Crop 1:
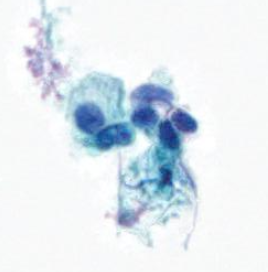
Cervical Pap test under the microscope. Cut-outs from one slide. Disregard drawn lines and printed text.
Finding: squamous metaplasia
Category: non-neoplastic finding
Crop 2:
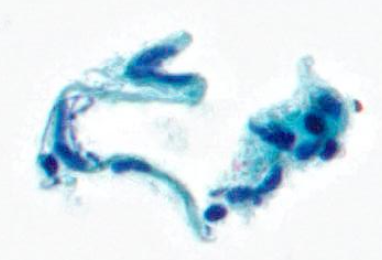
Finding: squamous metaplasia
Category: non-neoplastic finding
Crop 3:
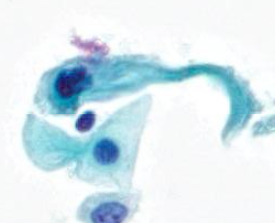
Finding: squamous metaplasia
Category: non-neoplastic finding
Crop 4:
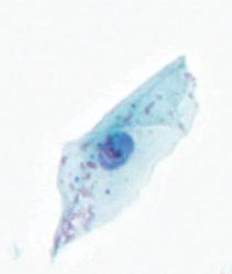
Finding: intermediate squamous cell(s)
Category: normal cellular component